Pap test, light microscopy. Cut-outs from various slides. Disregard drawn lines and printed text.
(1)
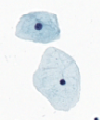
{"finding": "superficial squamous cell(s)", "category": "normal cellular component"}
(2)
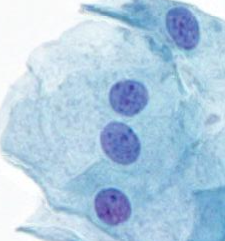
{"finding": "intermediate squamous cell(s)", "category": "normal cellular component"}
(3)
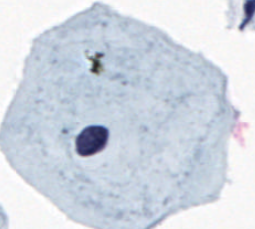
{"finding": "intermediate squamous cell(s)", "category": "normal cellular component"}
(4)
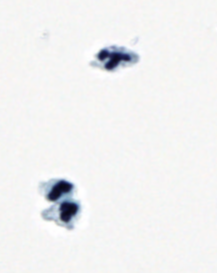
{"finding": "neutrophil(s)"}
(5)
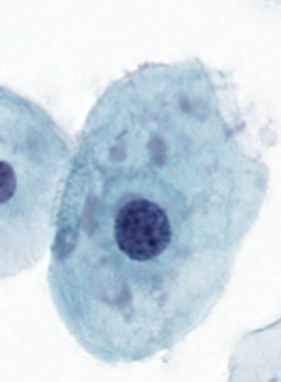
{"finding": "Gardnerella vaginalis", "category": "organism"}